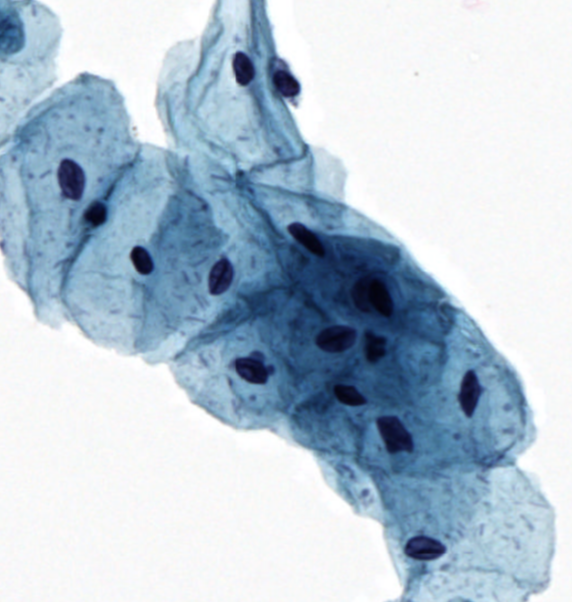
Pap test, light microscopy.
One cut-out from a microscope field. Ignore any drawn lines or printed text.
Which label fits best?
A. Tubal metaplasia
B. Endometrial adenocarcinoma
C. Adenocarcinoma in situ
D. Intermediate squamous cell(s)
D. Intermediate squamous cell(s)